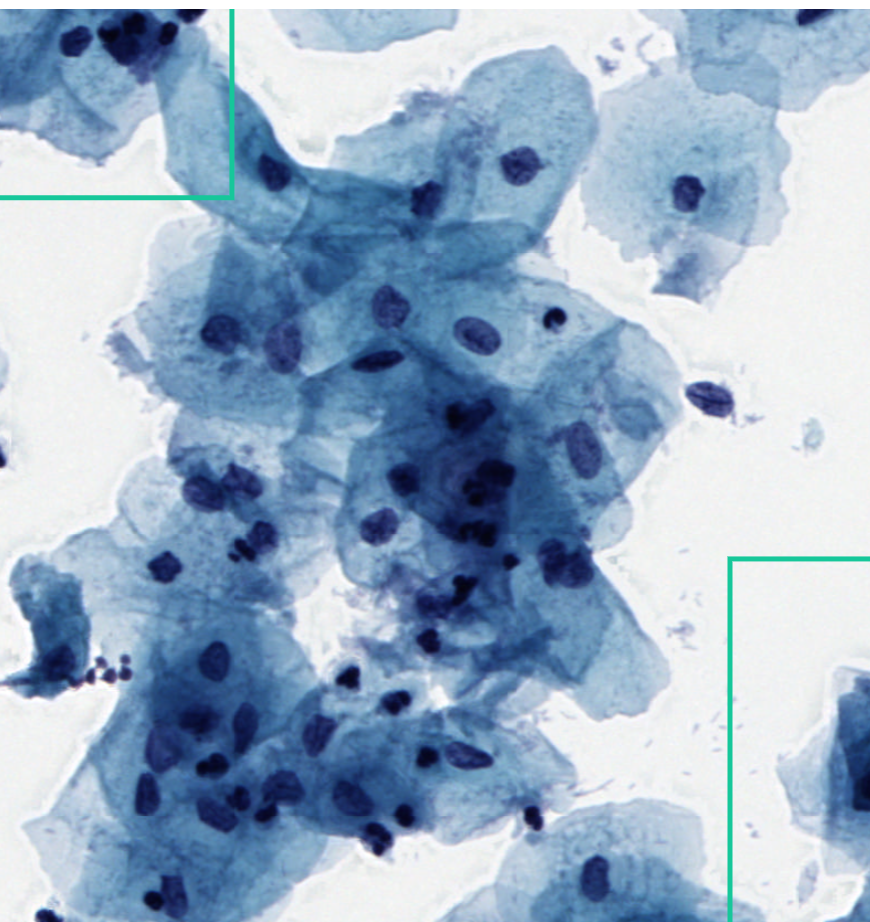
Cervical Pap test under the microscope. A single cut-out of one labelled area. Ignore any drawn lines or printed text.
Read as Candida spp.